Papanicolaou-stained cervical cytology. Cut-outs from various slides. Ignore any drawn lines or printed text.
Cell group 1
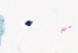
{"finding": "neutrophil(s)"}
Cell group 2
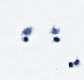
{"finding": "Trichomonas vaginalis", "category": "organism"}
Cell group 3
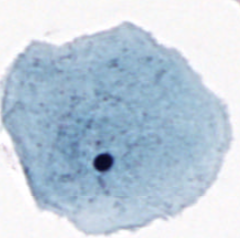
{"finding": "superficial squamous cell(s)", "category": "normal cellular component"}
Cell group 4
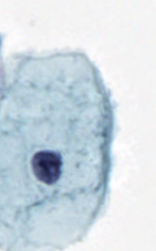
{"finding": "intermediate squamous cell(s)", "category": "normal cellular component"}
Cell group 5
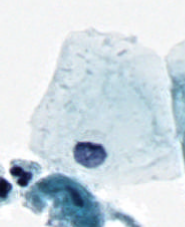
{"finding": "intermediate squamous cell(s)", "category": "normal cellular component"}